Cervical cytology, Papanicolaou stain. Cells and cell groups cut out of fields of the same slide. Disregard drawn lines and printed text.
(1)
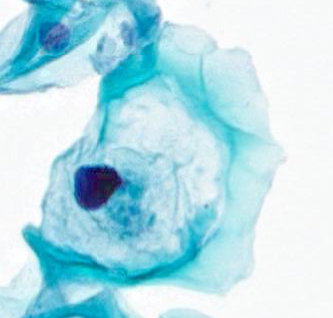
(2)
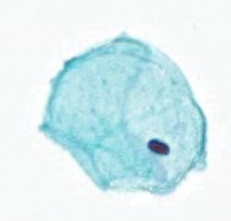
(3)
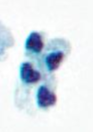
Image 1: low-grade squamous intraepithelial lesion (LSIL)
Image 2: superficial squamous cell(s)
Image 3: polymorphonuclear neutrophil(s)